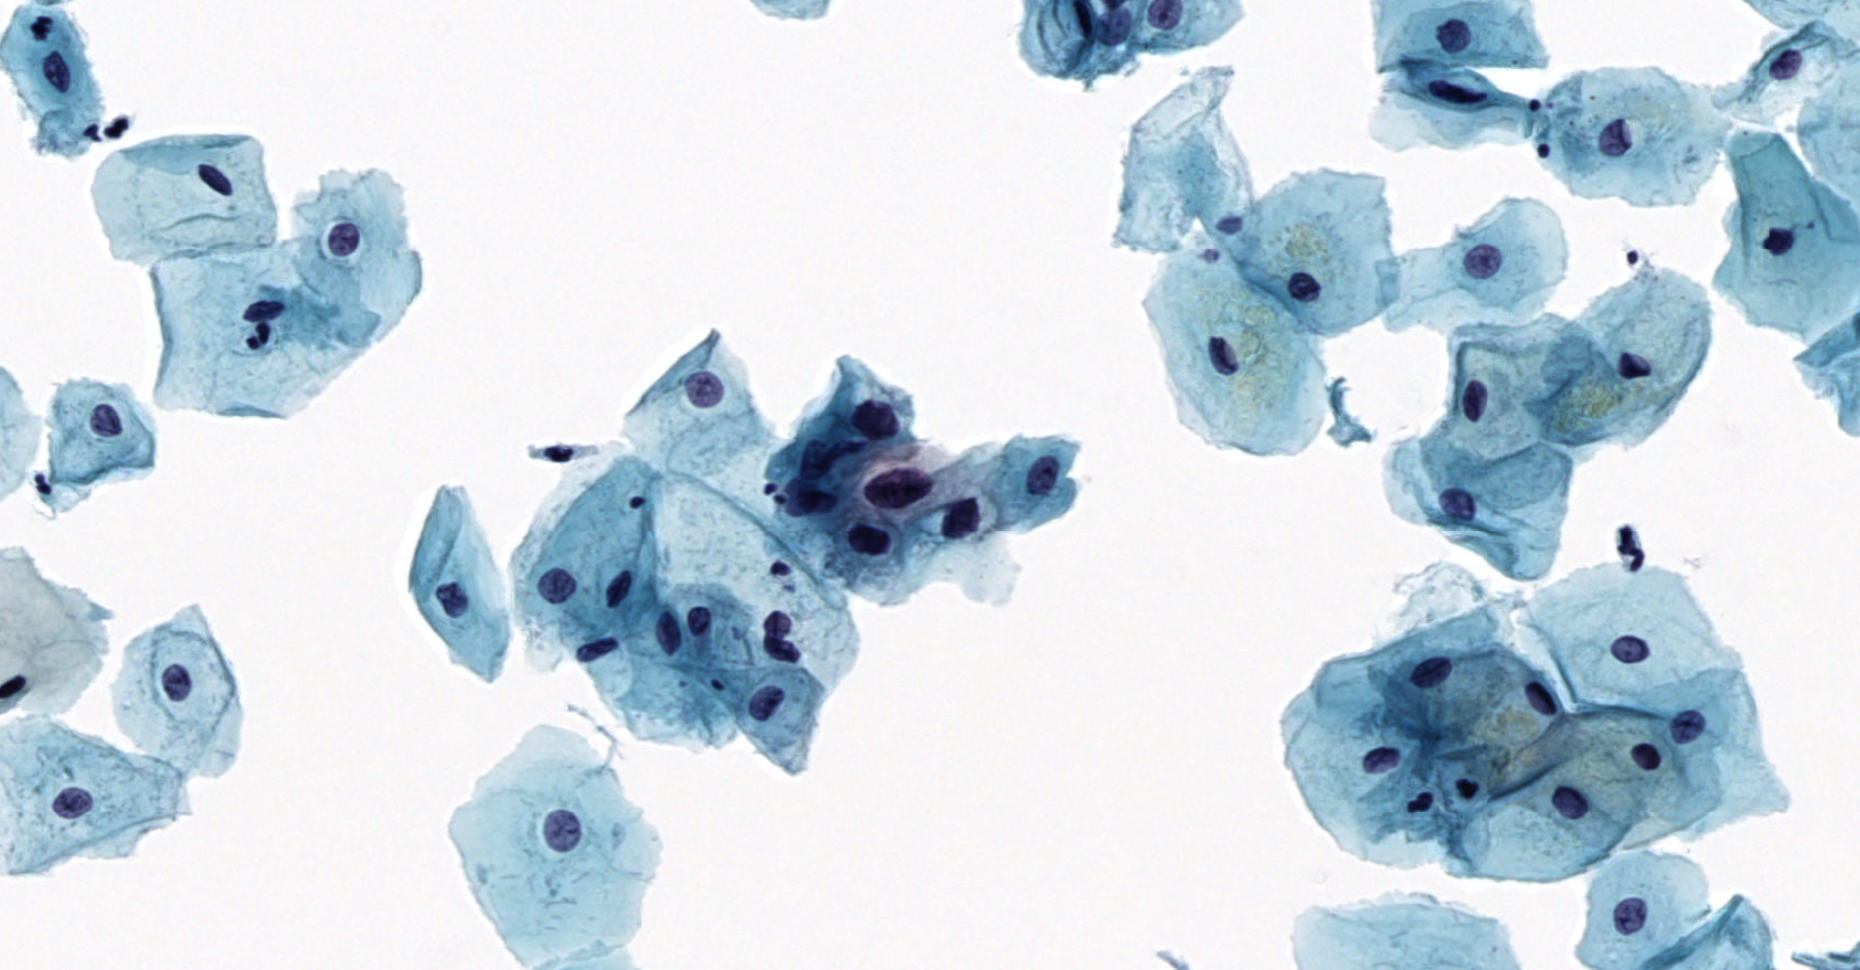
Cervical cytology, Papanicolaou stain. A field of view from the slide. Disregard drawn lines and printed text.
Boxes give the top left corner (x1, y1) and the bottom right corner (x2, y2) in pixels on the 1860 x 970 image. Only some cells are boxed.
1. Atypical squamous cells, cannot exclude HSIL (ASC-H): x1=701, y1=302, x2=1215, y2=676